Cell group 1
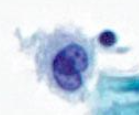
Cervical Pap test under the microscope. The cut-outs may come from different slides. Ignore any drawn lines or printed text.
Finding: histiocyte(s)
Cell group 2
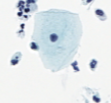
Finding: intermediate squamous cell(s)
Category: normal cellular component
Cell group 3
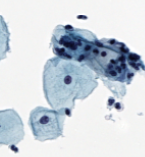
Finding: intermediate squamous cell(s)
Category: normal cellular component
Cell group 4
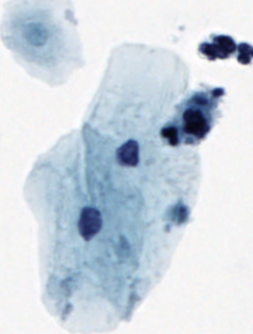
Finding: intermediate squamous cell(s)
Category: normal cellular component
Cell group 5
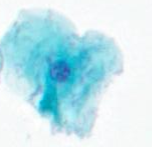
Finding: intermediate squamous cell(s)
Category: normal cellular component
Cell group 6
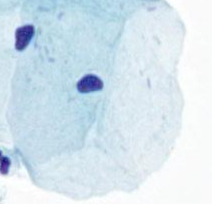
Finding: superficial squamous cell(s)
Category: normal cellular component
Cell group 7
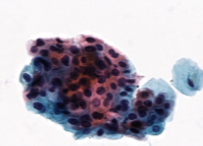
Finding: high-grade squamous intraepithelial lesion (HSIL)
Category: epithelial cell abnormality, squamous
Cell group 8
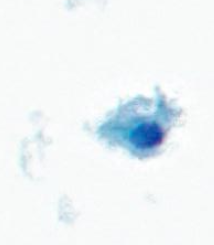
Finding: parabasal cell(s)
Category: normal cellular component